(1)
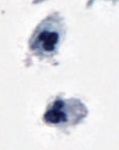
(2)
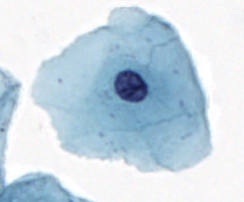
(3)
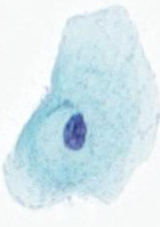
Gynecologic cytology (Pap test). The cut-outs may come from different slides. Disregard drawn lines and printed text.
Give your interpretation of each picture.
Image 1: polymorphonuclear neutrophil(s)
Image 2: intermediate squamous cell(s)
Image 3: intermediate squamous cell(s)